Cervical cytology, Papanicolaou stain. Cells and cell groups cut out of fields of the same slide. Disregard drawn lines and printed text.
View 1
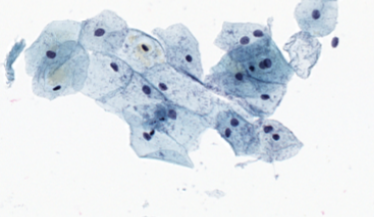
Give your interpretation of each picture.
Seen here: intermediate squamous cell(s) (category: normal cellular component).
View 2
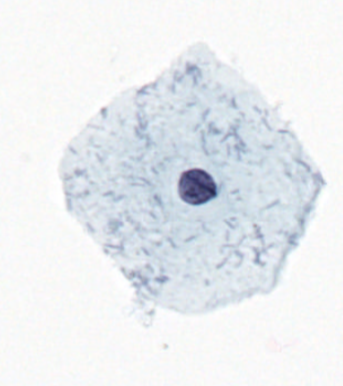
The finding here is intermediate squamous cell(s).
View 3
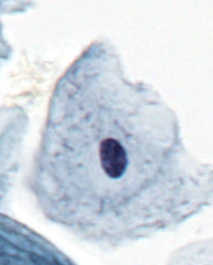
This shows intermediate squamous cell(s).